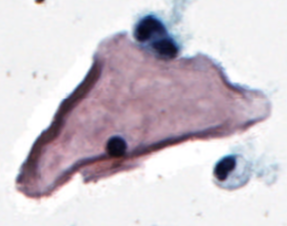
Papanicolaou-stained cervical cytology.
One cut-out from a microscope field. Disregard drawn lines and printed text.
Interpretation: superficial squamous cell(s).